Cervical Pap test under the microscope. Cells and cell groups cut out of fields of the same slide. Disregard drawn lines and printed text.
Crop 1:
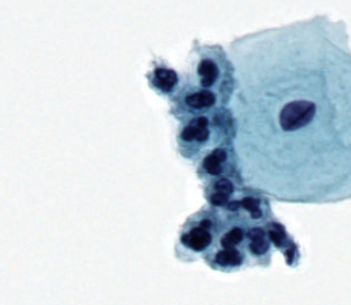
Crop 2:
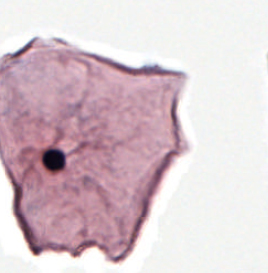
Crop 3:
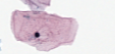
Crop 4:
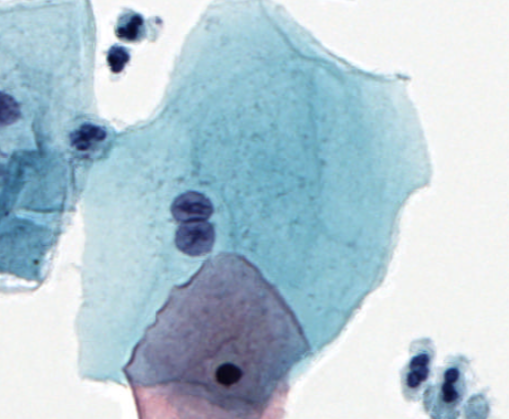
Crop 1: neutrophil(s)
Crop 2: superficial squamous cell(s)
Crop 3: superficial squamous cell(s)
Crop 4: intermediate squamous cell(s)